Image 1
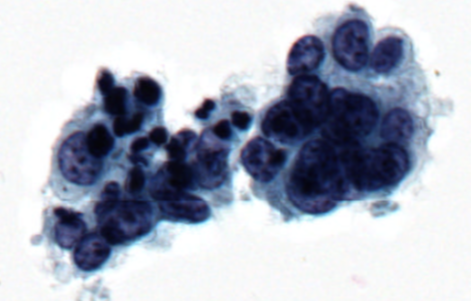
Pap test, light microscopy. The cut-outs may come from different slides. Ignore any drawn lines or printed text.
HSIL.
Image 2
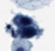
Parabasal cell(s).
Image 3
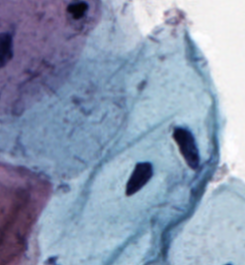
The finding here is intermediate squamous cell(s).
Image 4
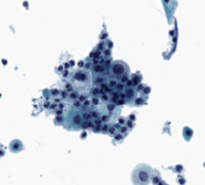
Interpretation: squamous metaplasia.
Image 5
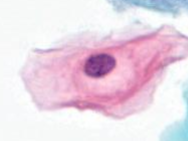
The finding here is superficial squamous cell(s).